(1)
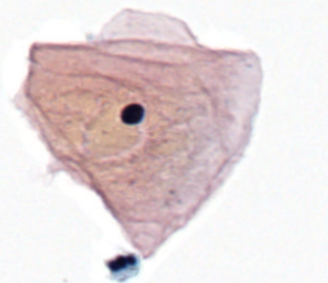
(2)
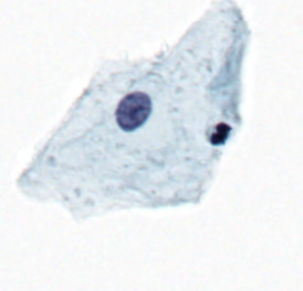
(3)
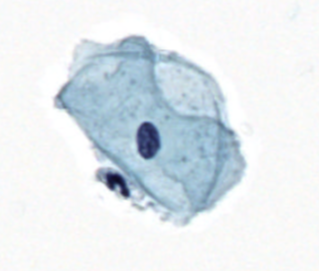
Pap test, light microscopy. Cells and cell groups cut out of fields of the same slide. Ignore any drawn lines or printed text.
{"image_1": "superficial squamous cell(s)", "image_2": "intermediate squamous cell(s)", "image_3": "intermediate squamous cell(s)"}